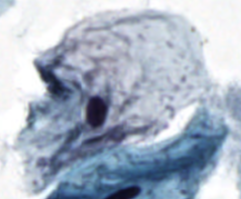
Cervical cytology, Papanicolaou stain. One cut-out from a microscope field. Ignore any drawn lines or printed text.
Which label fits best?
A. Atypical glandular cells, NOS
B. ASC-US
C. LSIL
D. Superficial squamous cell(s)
D. Superficial squamous cell(s)